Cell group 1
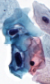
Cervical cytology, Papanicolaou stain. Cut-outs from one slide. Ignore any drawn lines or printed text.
LSIL. Category: epithelial cell abnormality, squamous.
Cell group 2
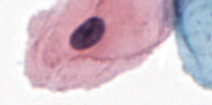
Intermediate squamous cell(s).